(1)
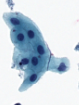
Pap test, light microscopy.
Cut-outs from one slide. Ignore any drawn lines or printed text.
Read as parabasal cell(s).
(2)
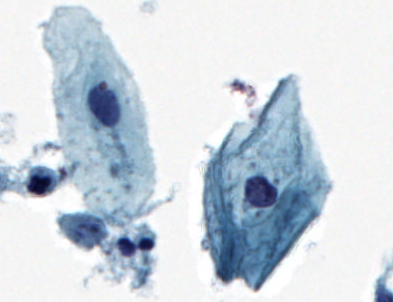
Intermediate squamous cell(s). Category: normal cellular component.